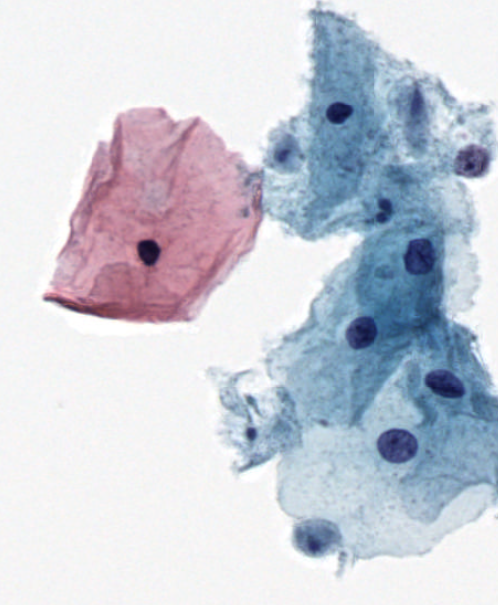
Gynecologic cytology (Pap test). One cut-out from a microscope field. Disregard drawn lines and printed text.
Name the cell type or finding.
Seen here: shift in flora suggestive of bacterial vaginosis (category: organism).